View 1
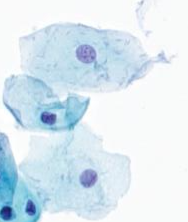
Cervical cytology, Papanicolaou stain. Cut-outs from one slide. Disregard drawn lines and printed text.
{"finding": "intermediate squamous cell(s)", "category": "normal cellular component"}
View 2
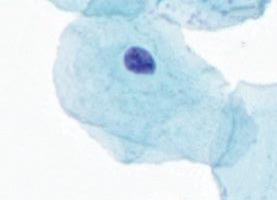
{"finding": "intermediate squamous cell(s)", "category": "normal cellular component"}
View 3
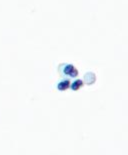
{"finding": "neutrophil(s)"}
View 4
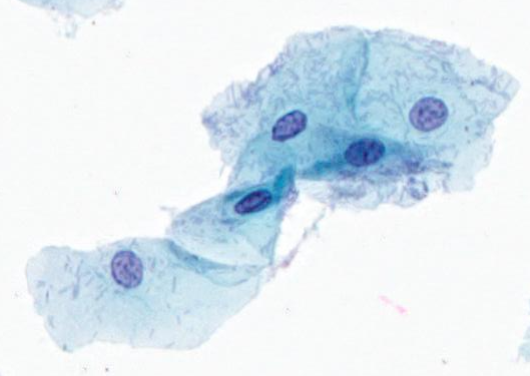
{"finding": "intermediate squamous cell(s)", "category": "normal cellular component"}
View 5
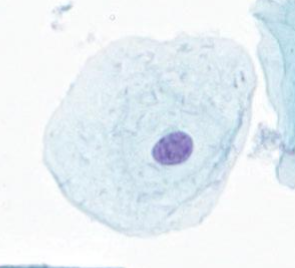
{"finding": "intermediate squamous cell(s)", "category": "normal cellular component"}
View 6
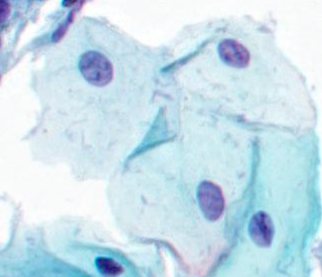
{"finding": "intermediate squamous cell(s)", "category": "normal cellular component"}
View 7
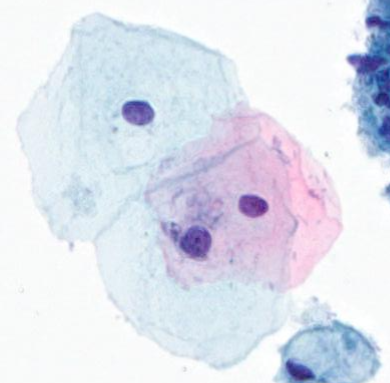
{"finding": "intermediate squamous cell(s)", "category": "normal cellular component"}
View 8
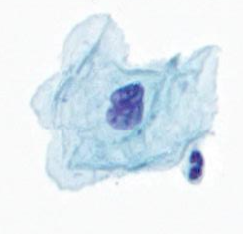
{"finding": "ASC-US", "category": "epithelial cell abnormality, squamous"}